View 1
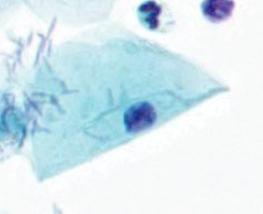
Gynecologic cytology (Pap test).
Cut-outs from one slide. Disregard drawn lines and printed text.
Finding: superficial squamous cell(s)
Category: normal cellular component
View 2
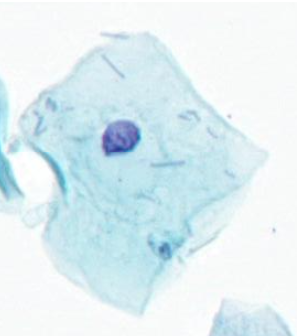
Finding: superficial squamous cell(s)
Category: normal cellular component
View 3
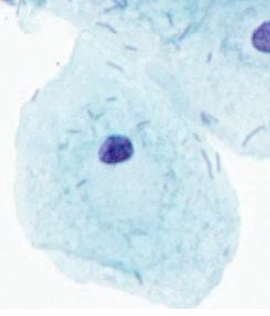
Finding: superficial squamous cell(s)
Category: normal cellular component